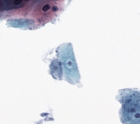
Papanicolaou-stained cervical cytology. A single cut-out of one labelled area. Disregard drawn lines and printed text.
Interpretation: squamous cell(s) with a perinuclear halo.